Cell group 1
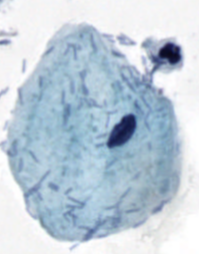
Cervical Pap test under the microscope.
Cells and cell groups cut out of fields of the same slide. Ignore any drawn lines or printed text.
{"finding": "intermediate squamous cell(s)", "category": "normal cellular component"}
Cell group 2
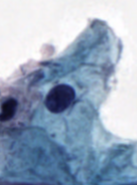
{"finding": "intermediate squamous cell(s)", "category": "normal cellular component"}
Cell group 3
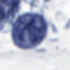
{"finding": "basal cell(s)", "category": "normal cellular component"}
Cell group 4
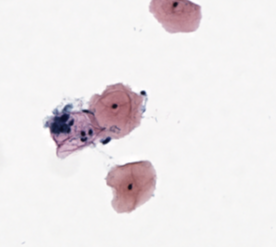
{"finding": "superficial squamous cell(s)", "category": "normal cellular component"}
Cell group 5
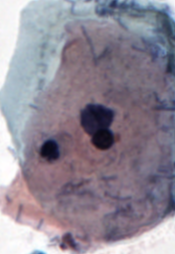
{"finding": "superficial squamous cell(s)", "category": "normal cellular component"}
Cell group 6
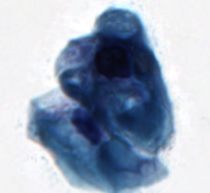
{"finding": "ASC-US", "category": "epithelial cell abnormality, squamous"}
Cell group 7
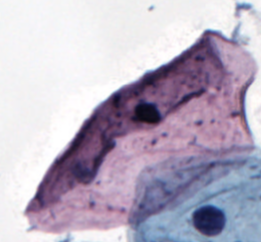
{"finding": "superficial squamous cell(s)", "category": "normal cellular component"}
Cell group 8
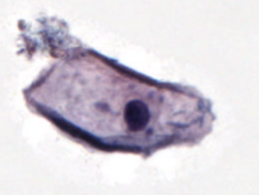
{"finding": "superficial squamous cell(s)", "category": "normal cellular component"}